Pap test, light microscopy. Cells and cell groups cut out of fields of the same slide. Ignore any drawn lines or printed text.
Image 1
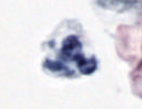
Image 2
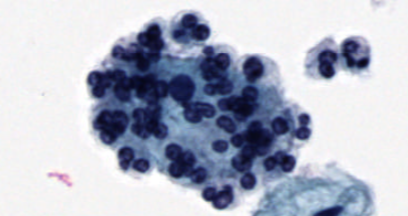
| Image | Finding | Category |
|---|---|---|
| 1 | neutrophil(s) | - |
| 2 | neutrophil(s) | - |